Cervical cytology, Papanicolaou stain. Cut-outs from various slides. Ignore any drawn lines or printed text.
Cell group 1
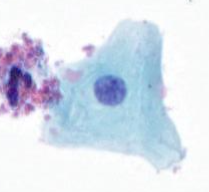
Finding: atypical squamous cells of undetermined significance (ASC-US)
Category: epithelial cell abnormality, squamous
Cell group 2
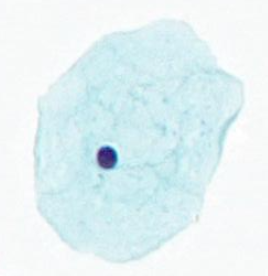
Finding: superficial squamous cell(s)
Category: normal cellular component
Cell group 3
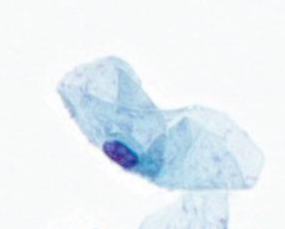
Finding: atypical squamous cells of undetermined significance (ASC-US)
Category: epithelial cell abnormality, squamous
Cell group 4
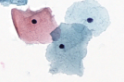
Finding: superficial squamous cell(s)
Category: normal cellular component
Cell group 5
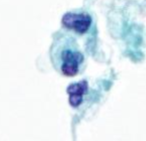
Finding: polymorphonuclear neutrophil(s)
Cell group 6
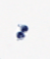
Finding: polymorphonuclear neutrophil(s)
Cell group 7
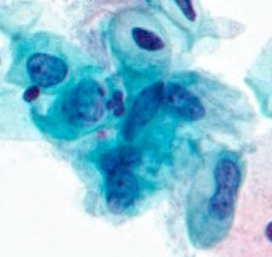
Finding: atypical squamous cells, cannot exclude HSIL (ASC-H)
Category: epithelial cell abnormality, squamous
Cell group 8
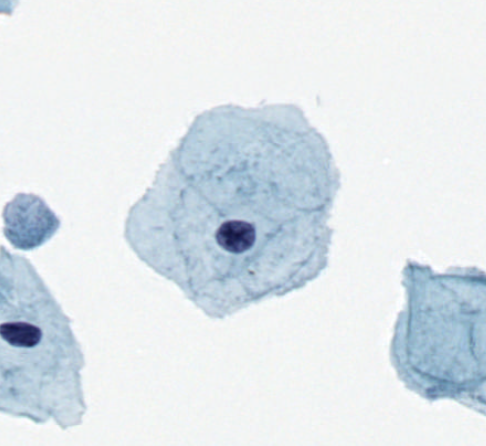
Finding: intermediate squamous cell(s)
Category: normal cellular component